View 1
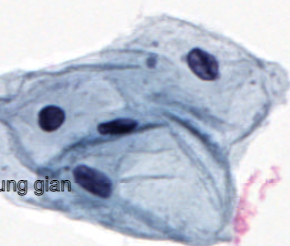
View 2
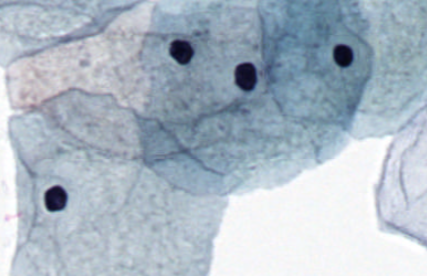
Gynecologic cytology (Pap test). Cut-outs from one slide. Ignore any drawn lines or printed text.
View 1: intermediate squamous cell(s)
View 2: superficial squamous cell(s)